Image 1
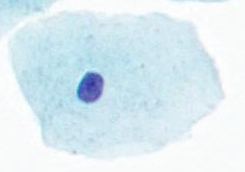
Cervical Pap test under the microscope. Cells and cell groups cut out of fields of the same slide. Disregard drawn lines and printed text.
Intermediate squamous cell(s). Category: normal cellular component.
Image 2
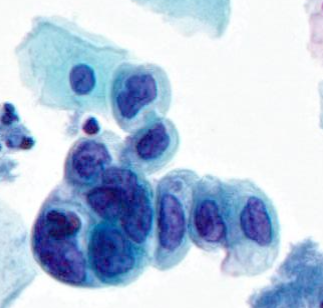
Read as HSIL.